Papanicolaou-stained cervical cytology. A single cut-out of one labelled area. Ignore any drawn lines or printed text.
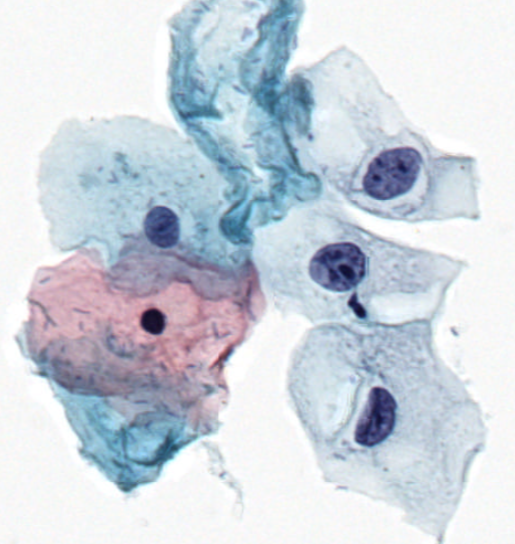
This shows low-grade squamous intraepithelial lesion (LSIL).